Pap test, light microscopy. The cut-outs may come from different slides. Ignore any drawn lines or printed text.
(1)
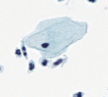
Interpretation: intermediate squamous cell(s).
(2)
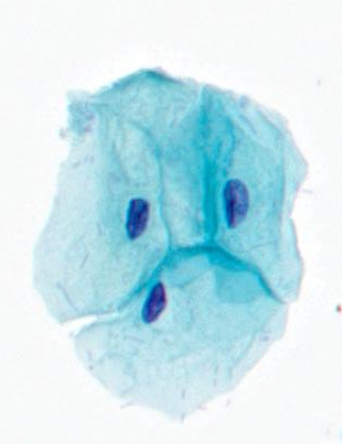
Seen here: superficial squamous cell(s) (category: normal cellular component).